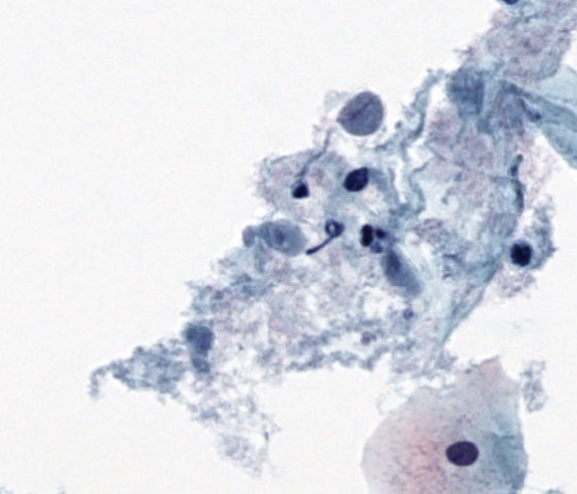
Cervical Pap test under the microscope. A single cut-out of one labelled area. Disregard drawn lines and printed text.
Trichomonas vaginalis.